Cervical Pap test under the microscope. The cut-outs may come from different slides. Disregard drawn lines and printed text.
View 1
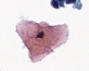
Seen here: superficial squamous cell(s) (category: normal cellular component).
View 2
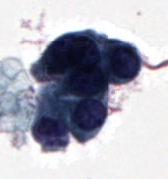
Atypical endocervical cells, NOS.
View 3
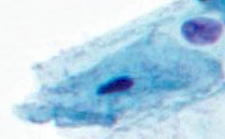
Interpretation: superficial squamous cell(s).